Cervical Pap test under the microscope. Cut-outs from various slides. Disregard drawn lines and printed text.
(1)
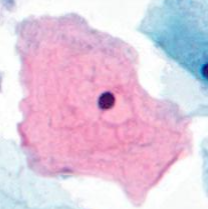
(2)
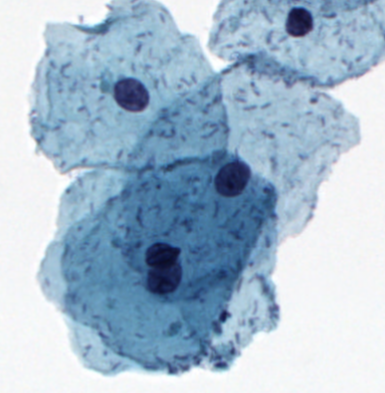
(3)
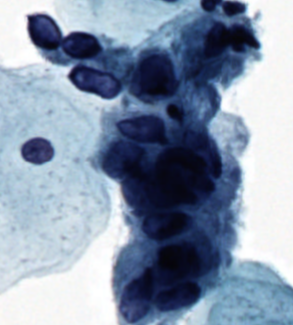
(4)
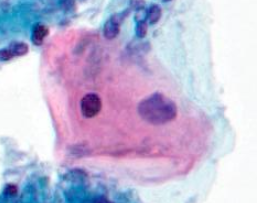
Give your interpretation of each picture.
Image 1: superficial squamous cell(s)
Image 2: intermediate squamous cell(s)
Image 3: adenocarcinoma in situ (AIS)
Image 4: superficial squamous cell(s)